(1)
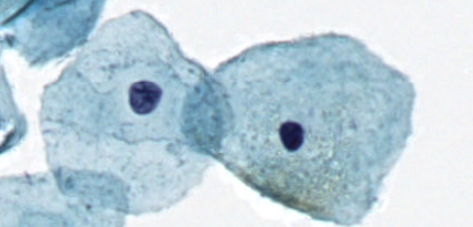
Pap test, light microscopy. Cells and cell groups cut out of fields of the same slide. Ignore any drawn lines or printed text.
Intermediate squamous cell(s). Category: normal cellular component.
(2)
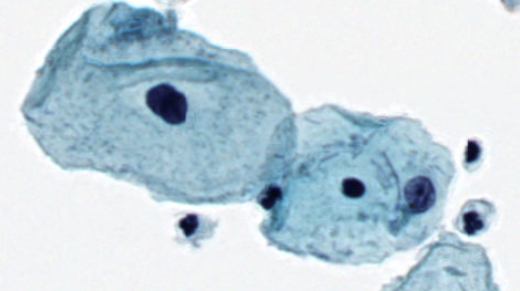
Interpretation: intermediate squamous cell(s).
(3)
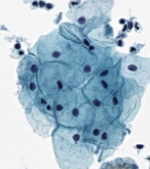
Seen here: intermediate squamous cell(s) (category: normal cellular component).